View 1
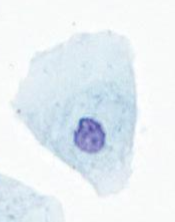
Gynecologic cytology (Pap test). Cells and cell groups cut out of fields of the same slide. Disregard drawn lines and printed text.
Seen here: intermediate squamous cell(s) (category: normal cellular component).
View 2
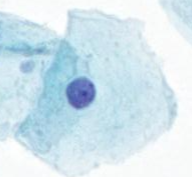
Intermediate squamous cell(s).
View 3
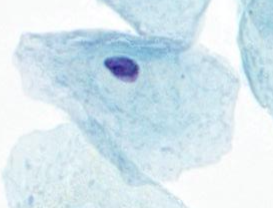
This shows intermediate squamous cell(s).
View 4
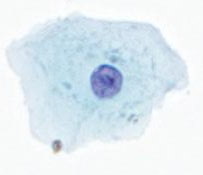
This shows intermediate squamous cell(s).